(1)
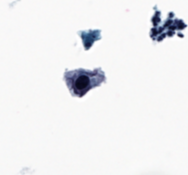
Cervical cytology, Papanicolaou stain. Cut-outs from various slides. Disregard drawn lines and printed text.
{"finding": "LSIL", "category": "epithelial cell abnormality, squamous"}
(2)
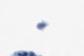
{"finding": "Trichomonas vaginalis", "category": "organism"}
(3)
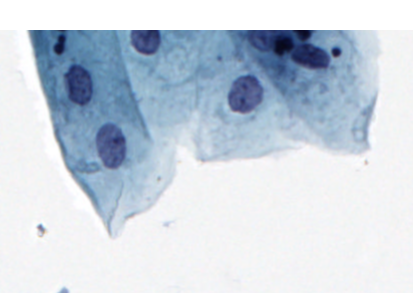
{"finding": "intermediate squamous cell(s)", "category": "normal cellular component"}
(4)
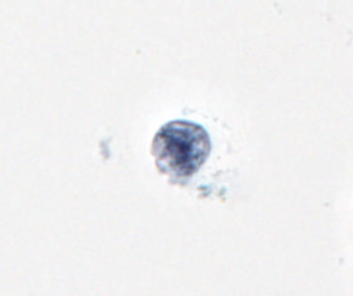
{"finding": "Trichomonas vaginalis", "category": "organism"}